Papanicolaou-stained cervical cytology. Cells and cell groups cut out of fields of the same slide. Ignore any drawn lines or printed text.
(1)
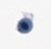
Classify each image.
Interpretation: parabasal cell(s).
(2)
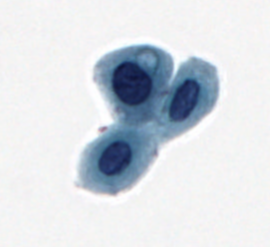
This shows parabasal cell(s).
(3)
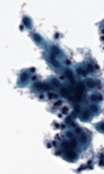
This shows parabasal cell(s).
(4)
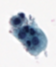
Interpretation: basal cell(s).
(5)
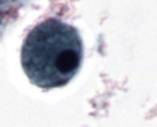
Read as parabasal cell(s).